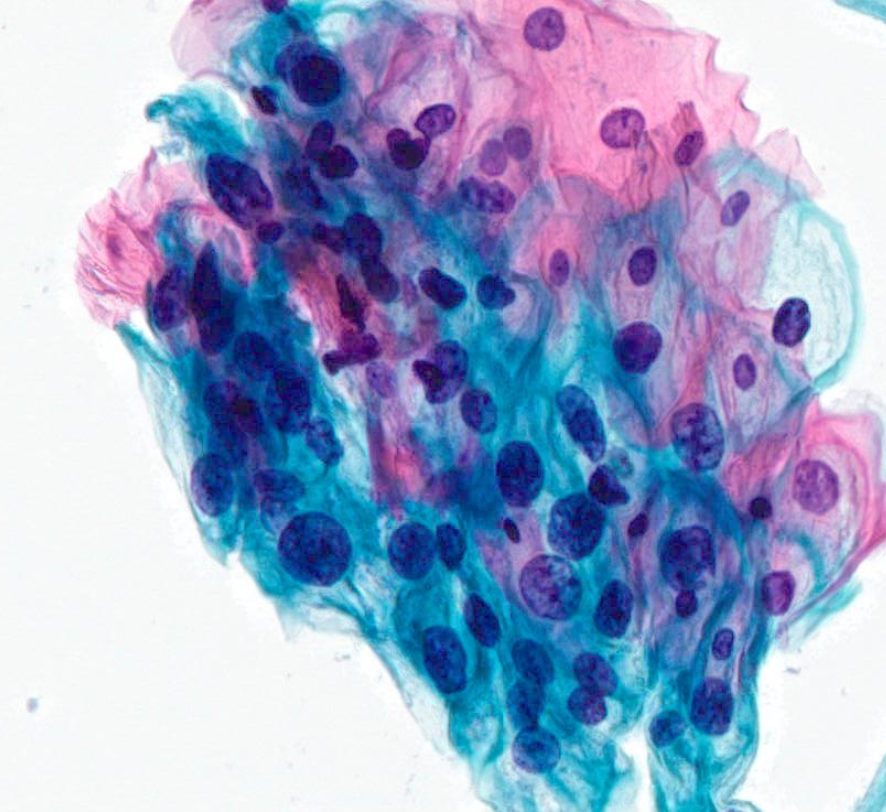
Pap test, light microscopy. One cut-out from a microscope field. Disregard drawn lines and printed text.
LSIL. Category: epithelial cell abnormality, squamous.